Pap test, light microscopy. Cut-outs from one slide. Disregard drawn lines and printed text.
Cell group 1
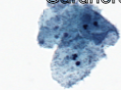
{"finding": "Gardnerella vaginalis", "category": "organism"}
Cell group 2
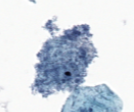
{"finding": "Gardnerella vaginalis", "category": "organism"}
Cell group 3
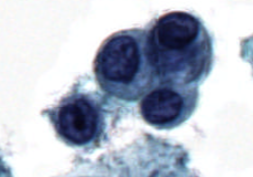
{"finding": "atypical endocervical cells, favor neoplastic", "category": "epithelial cell abnormality, glandular"}
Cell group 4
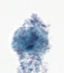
{"finding": "Gardnerella vaginalis", "category": "organism"}